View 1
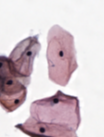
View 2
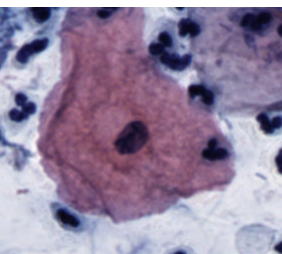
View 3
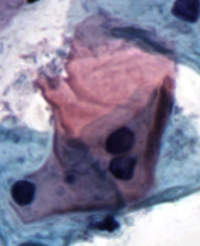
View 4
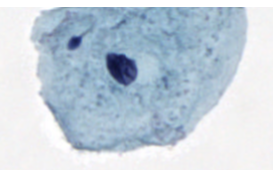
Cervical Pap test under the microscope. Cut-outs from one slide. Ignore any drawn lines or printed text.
View 1: superficial squamous cell(s)
View 2: superficial squamous cell(s)
View 3: superficial squamous cell(s)
View 4: intermediate squamous cell(s)